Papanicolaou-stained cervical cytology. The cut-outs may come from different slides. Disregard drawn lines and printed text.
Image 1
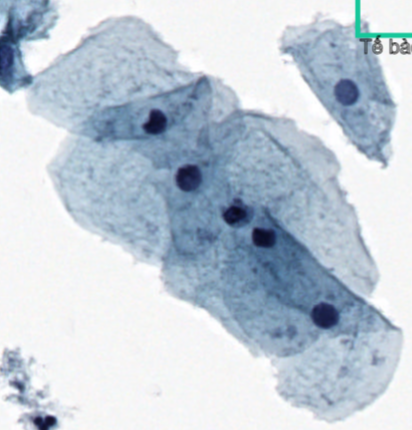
Interpretation: superficial squamous cell(s).
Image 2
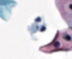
The finding here is Trichomonas vaginalis.
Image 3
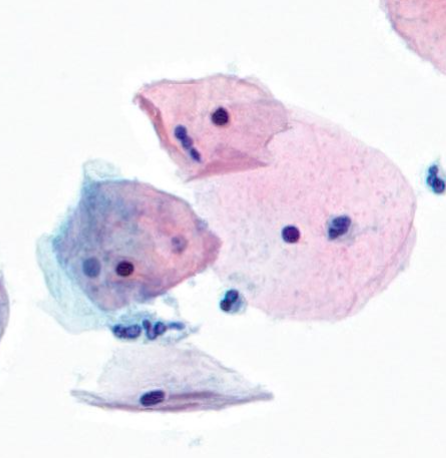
Seen here: superficial squamous cell(s) (category: normal cellular component).